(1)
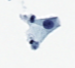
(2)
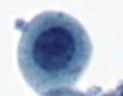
Pap test, light microscopy.
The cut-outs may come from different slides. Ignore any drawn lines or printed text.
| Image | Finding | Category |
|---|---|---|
| 1 | squamous cell(s) with repair | non-neoplastic finding |
| 2 | parabasal cell(s) | normal cellular component |